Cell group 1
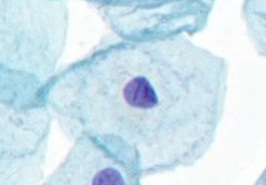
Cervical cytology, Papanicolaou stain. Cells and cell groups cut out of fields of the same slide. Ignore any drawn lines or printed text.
Read as intermediate squamous cell(s).
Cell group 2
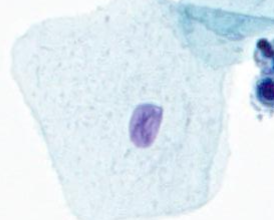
This shows intermediate squamous cell(s).
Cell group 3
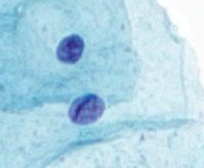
Intermediate squamous cell(s).
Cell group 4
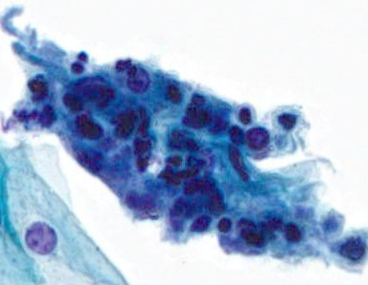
Read as endocervical cell(s).
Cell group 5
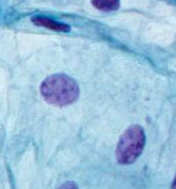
Interpretation: intermediate squamous cell(s).
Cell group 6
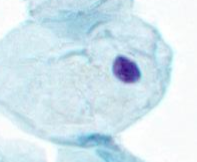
The finding here is superficial squamous cell(s).